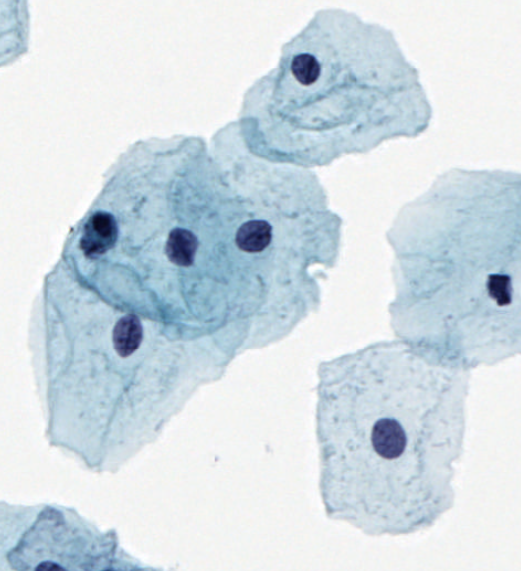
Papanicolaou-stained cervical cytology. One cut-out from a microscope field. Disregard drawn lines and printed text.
{"finding": "intermediate squamous cell(s)", "category": "normal cellular component"}